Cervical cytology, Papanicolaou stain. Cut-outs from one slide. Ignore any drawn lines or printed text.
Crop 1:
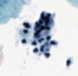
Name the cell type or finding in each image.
Neutrophil(s).
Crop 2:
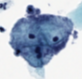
Interpretation: shift in flora suggestive of bacterial vaginosis.
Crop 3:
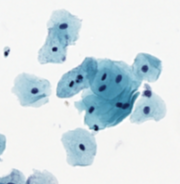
Intermediate squamous cell(s). Category: normal cellular component.
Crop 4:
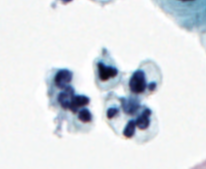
The finding here is neutrophil(s).
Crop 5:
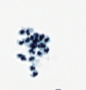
Neutrophil(s).